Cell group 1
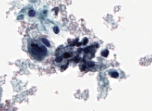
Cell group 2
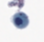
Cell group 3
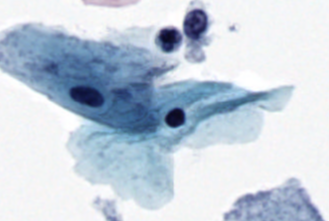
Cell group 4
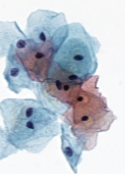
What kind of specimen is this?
Papanicolaou-stained cervical cytology.
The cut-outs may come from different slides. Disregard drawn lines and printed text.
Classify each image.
Cell group 1: high-grade squamous intraepithelial lesion (HSIL)
Cell group 2: squamous metaplasia
Cell group 3: superficial squamous cell(s)
Cell group 4: intermediate squamous cell(s)